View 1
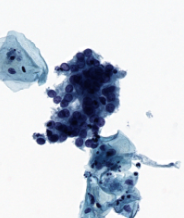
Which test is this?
Gynecologic cytology (Pap test).
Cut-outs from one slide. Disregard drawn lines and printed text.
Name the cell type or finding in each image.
ASC-H. Category: epithelial cell abnormality, squamous.
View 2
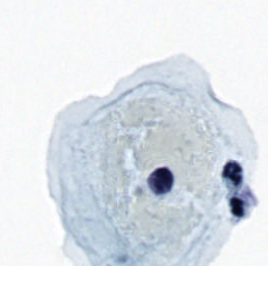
Intermediate squamous cell(s).
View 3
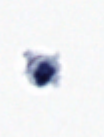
Neutrophil(s).
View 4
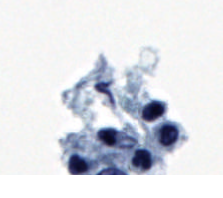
The finding here is neutrophil(s).
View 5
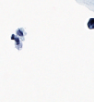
Interpretation: neutrophil(s).
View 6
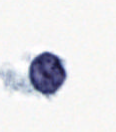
High-grade squamous intraepithelial lesion (HSIL). Category: epithelial cell abnormality, squamous.
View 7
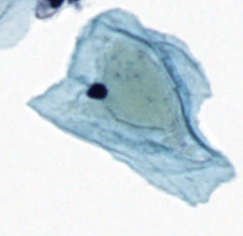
Seen here: superficial squamous cell(s) (category: normal cellular component).
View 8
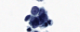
Read as high-grade squamous intraepithelial lesion (HSIL).